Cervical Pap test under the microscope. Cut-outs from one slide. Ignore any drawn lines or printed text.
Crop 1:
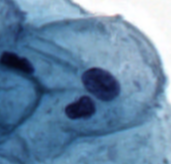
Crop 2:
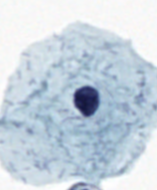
Crop 1: intermediate squamous cell(s)
Crop 2: intermediate squamous cell(s)